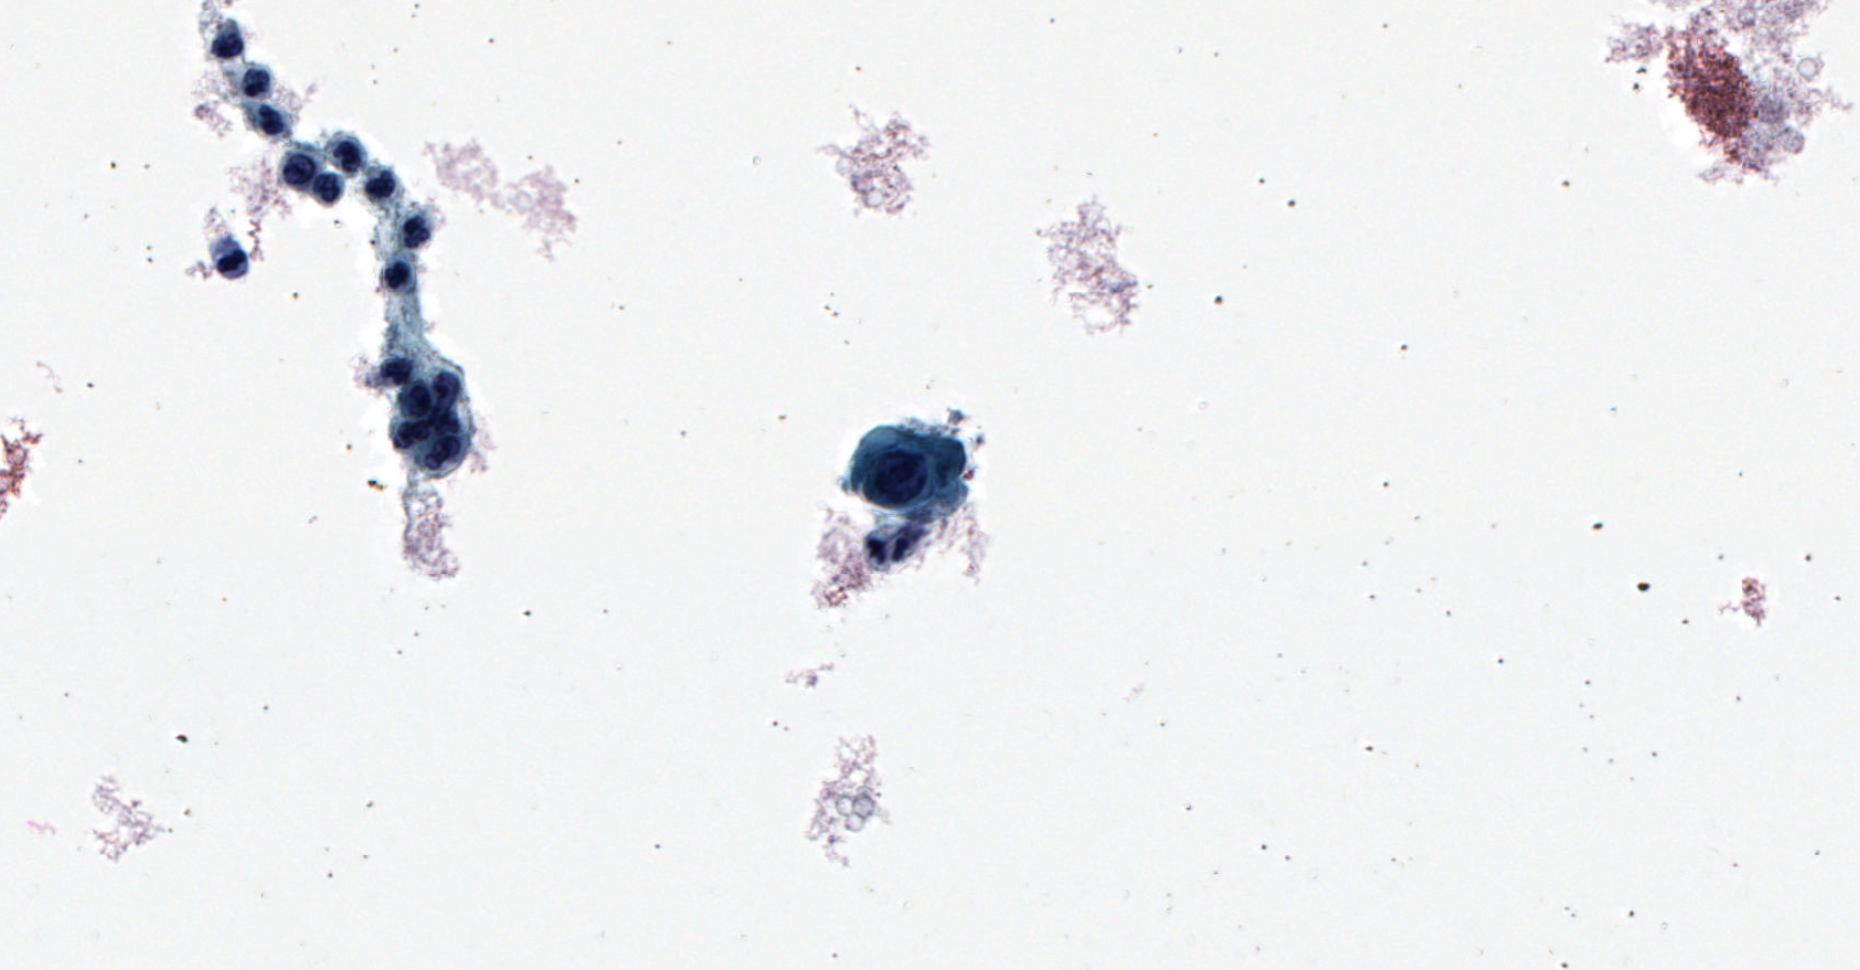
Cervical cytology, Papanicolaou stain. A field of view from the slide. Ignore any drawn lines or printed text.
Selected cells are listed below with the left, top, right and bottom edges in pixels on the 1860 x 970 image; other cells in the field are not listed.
- left=185, top=2, right=586, bottom=556: polymorphonuclear neutrophil(s)